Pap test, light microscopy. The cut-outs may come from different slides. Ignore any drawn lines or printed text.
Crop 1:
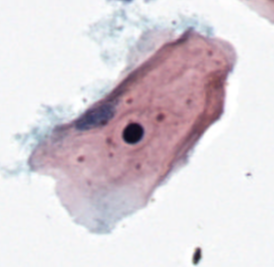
Finding: superficial squamous cell(s)
Category: normal cellular component
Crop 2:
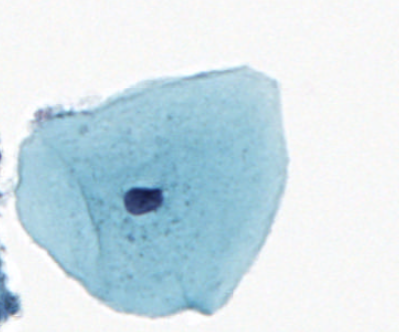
Finding: intermediate squamous cell(s)
Category: normal cellular component
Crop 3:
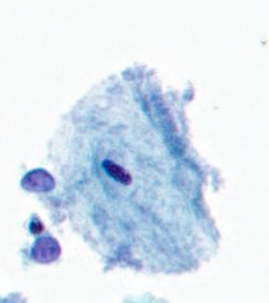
Finding: shift in flora suggestive of bacterial vaginosis
Category: organism
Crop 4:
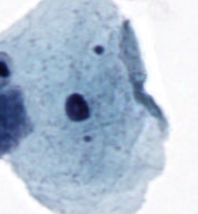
Finding: superficial squamous cell(s)
Category: normal cellular component
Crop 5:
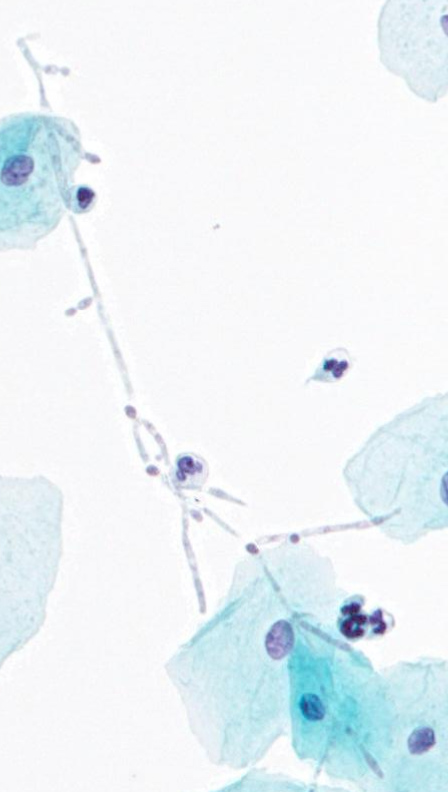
Finding: Candida spp.
Category: organism
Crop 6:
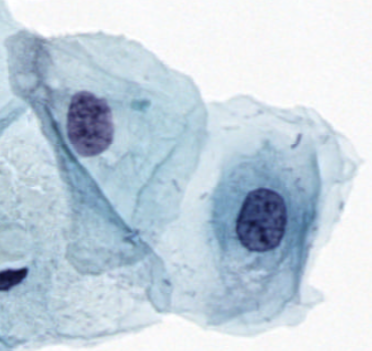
Finding: ASC-US
Category: epithelial cell abnormality, squamous